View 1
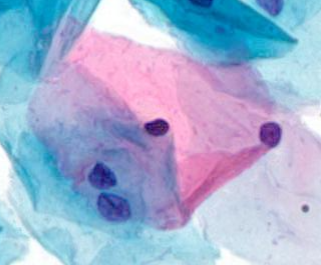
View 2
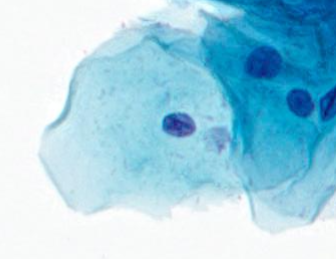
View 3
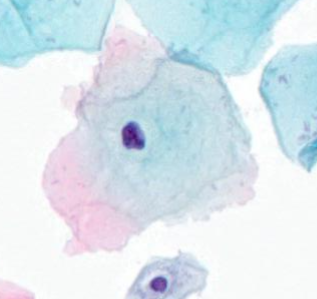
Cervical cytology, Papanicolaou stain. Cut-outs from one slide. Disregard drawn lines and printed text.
View 1: superficial squamous cell(s)
View 2: intermediate squamous cell(s)
View 3: superficial squamous cell(s)